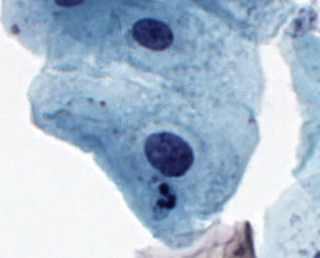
Papanicolaou-stained cervical cytology.
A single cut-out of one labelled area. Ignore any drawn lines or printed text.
{"finding": "intermediate squamous cell(s)", "category": "normal cellular component"}